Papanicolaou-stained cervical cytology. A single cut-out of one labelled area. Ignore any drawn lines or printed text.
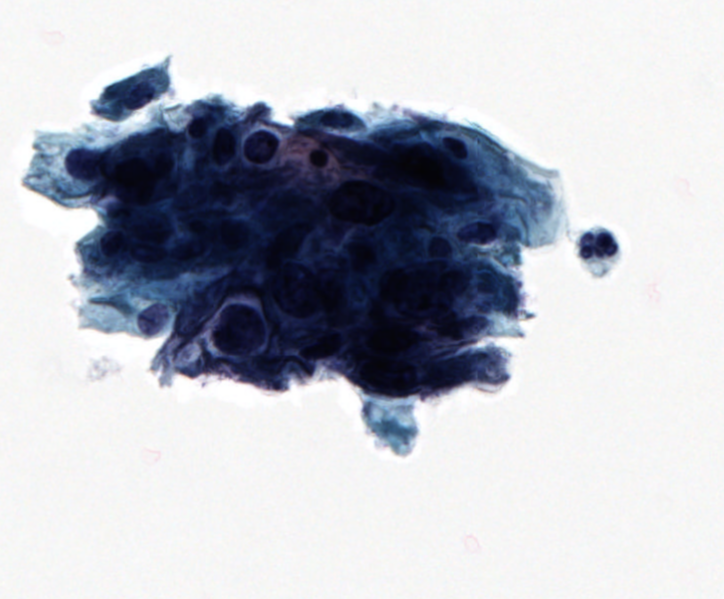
Seen here: LSIL (category: epithelial cell abnormality, squamous).